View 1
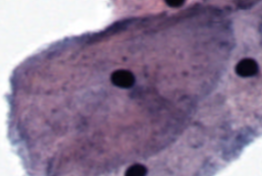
Papanicolaou-stained cervical cytology.
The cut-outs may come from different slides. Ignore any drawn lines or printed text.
This shows superficial squamous cell(s).
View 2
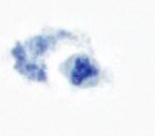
The finding here is polymorphonuclear neutrophil(s).
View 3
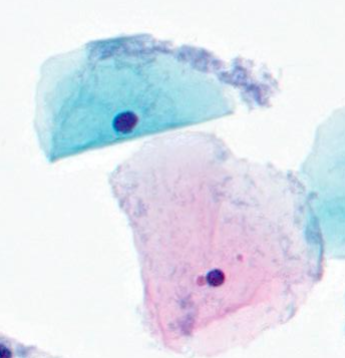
Superficial squamous cell(s). Category: normal cellular component.
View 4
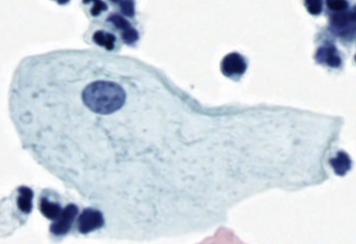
Intermediate squamous cell(s). Category: normal cellular component.
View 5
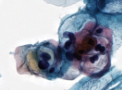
Read as low-grade squamous intraepithelial lesion (LSIL).
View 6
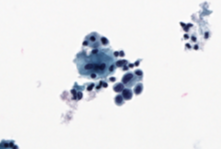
This shows HSIL.